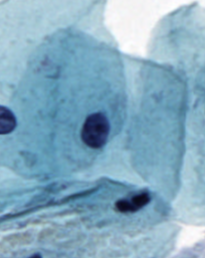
Cervical Pap test under the microscope.
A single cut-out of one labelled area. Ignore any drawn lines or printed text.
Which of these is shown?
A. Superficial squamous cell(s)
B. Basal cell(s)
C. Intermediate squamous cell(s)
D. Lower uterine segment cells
C. Intermediate squamous cell(s)